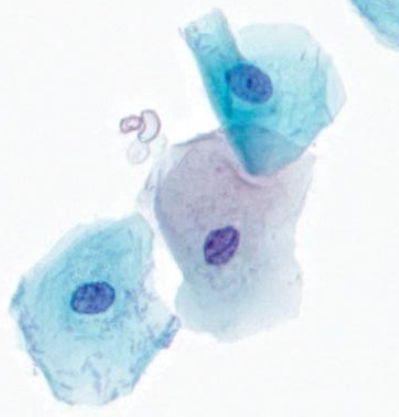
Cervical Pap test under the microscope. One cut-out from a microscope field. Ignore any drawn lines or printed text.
Finding: intermediate squamous cell(s)
Category: normal cellular component